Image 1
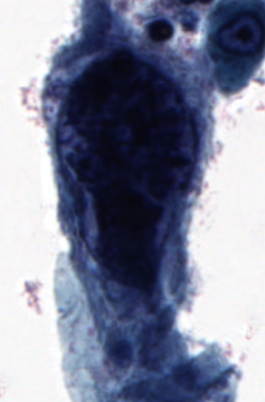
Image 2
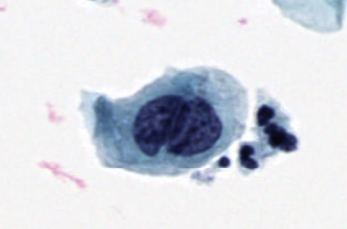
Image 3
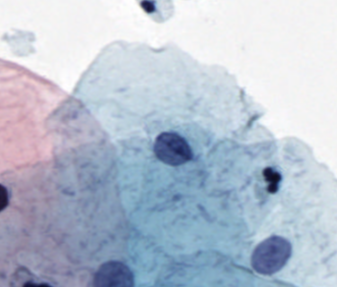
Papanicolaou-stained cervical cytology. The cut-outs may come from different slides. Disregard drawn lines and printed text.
Image 1: cell(s) infected with herpes simplex virus (HSV)
Image 2: atypical squamous cells, cannot exclude HSIL (ASC-H)
Image 3: intermediate squamous cell(s)